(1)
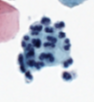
Pap test, light microscopy.
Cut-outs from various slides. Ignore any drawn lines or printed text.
The finding here is neutrophil(s).
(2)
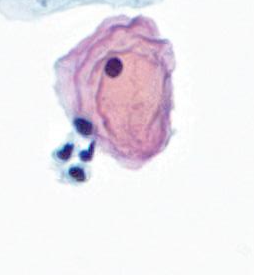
Superficial squamous cell(s).
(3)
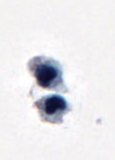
Interpretation: neutrophil(s).
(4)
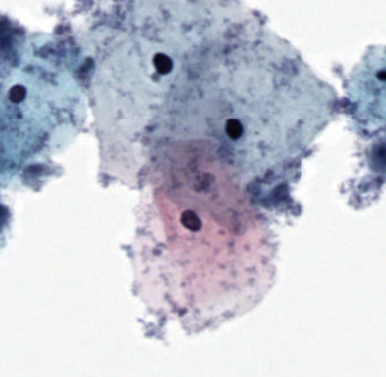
Gardnerella vaginalis. Category: organism.
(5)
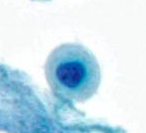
Parabasal cell(s). Category: normal cellular component.
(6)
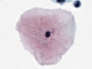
Superficial squamous cell(s).
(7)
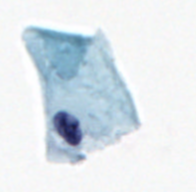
Interpretation: intermediate squamous cell(s).
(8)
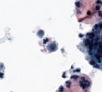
The finding here is Trichomonas vaginalis.